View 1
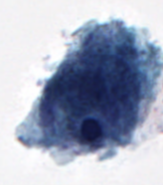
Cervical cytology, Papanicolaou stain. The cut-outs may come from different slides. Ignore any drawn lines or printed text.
{"finding": "superficial squamous cell(s)", "category": "normal cellular component"}
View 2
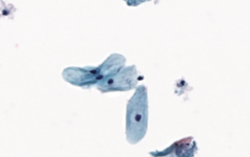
{"finding": "intermediate squamous cell(s)", "category": "normal cellular component"}
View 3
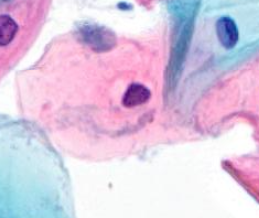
{"finding": "intermediate squamous cell(s)", "category": "normal cellular component"}
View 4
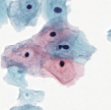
{"finding": "superficial squamous cell(s)", "category": "normal cellular component"}
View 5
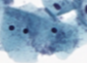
{"finding": "Gardnerella vaginalis", "category": "organism"}